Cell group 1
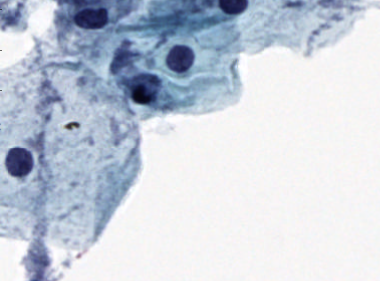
Cervical Pap test under the microscope.
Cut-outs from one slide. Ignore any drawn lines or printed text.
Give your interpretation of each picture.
Read as intermediate squamous cell(s).
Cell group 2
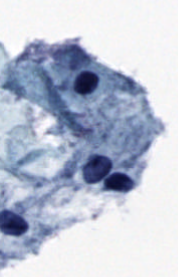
Read as intermediate squamous cell(s).
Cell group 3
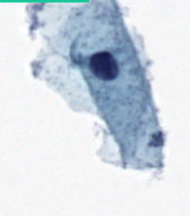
Intermediate squamous cell(s).
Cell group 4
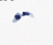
Read as polymorphonuclear neutrophil(s).